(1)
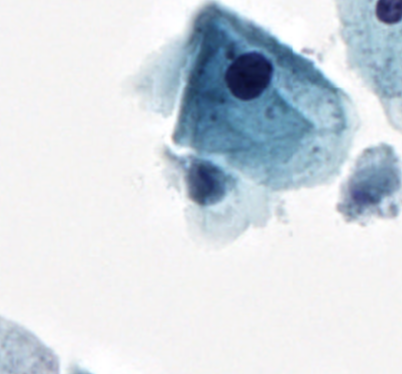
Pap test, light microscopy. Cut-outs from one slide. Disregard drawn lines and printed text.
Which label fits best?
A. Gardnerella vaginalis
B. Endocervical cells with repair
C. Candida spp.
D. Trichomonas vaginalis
D. Trichomonas vaginalis
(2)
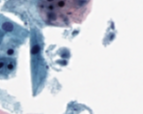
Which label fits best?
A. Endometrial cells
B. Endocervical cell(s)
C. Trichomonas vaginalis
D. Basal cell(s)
C. Trichomonas vaginalis
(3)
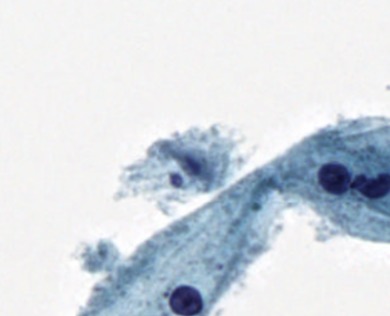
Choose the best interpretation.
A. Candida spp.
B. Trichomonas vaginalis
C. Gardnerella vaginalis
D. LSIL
B. Trichomonas vaginalis